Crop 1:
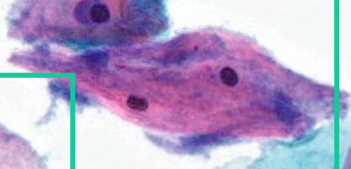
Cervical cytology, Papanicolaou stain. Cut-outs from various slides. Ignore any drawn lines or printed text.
Read as superficial squamous cell(s).
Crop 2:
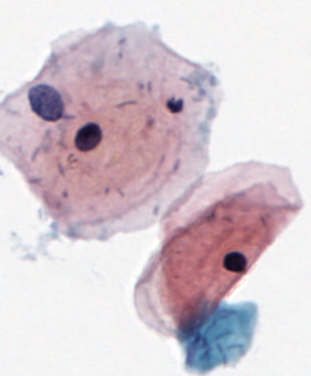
The finding here is superficial squamous cell(s).
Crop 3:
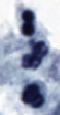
Interpretation: polymorphonuclear neutrophil(s).
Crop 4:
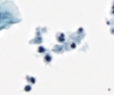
This shows Trichomonas vaginalis.
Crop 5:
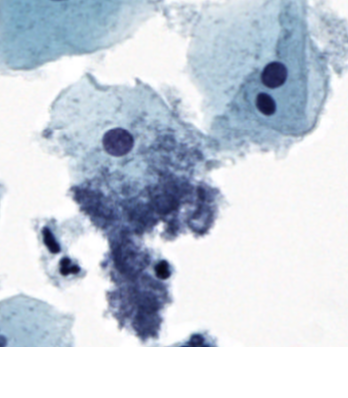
Gardnerella vaginalis (shift in flora suggestive of bacterial vaginosis).
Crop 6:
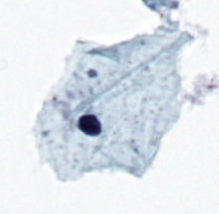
Interpretation: intermediate squamous cell(s).
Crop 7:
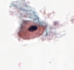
Keratotic change. Category: non-neoplastic finding.
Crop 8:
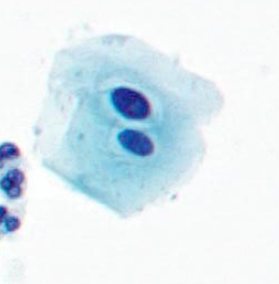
This shows low-grade squamous intraepithelial lesion (LSIL).